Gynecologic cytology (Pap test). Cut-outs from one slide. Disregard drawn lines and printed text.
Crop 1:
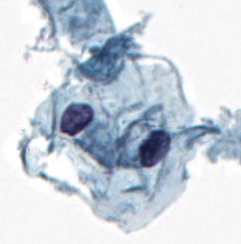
Intermediate squamous cell(s).
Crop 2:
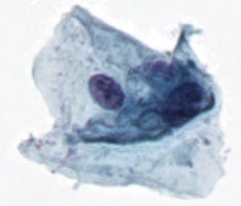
Intermediate squamous cell(s).
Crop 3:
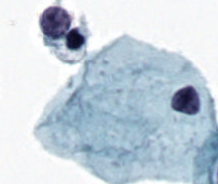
Read as intermediate squamous cell(s).
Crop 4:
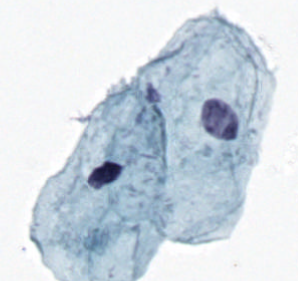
Read as intermediate squamous cell(s).
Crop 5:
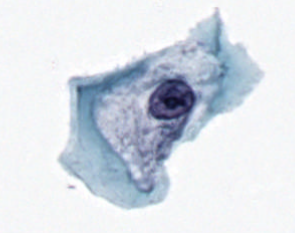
Read as low-grade squamous intraepithelial lesion (LSIL).
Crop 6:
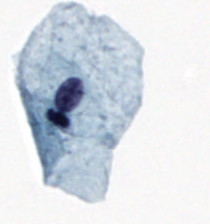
Read as intermediate squamous cell(s).